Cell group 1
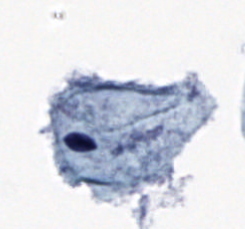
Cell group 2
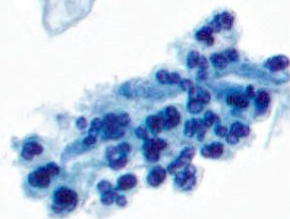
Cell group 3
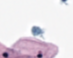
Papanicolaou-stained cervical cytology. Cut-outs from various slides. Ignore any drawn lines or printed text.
Cell group 1: shift in flora suggestive of bacterial vaginosis
Cell group 2: polymorphonuclear neutrophil(s)
Cell group 3: Trichomonas vaginalis